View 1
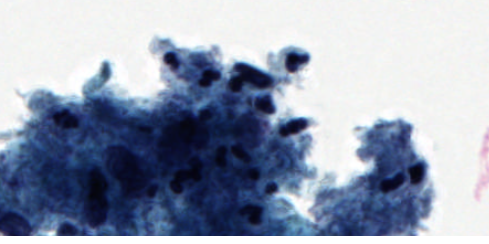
Cervical cytology, Papanicolaou stain.
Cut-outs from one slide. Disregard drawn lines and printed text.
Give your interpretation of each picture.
The finding here is polymorphonuclear neutrophil(s).
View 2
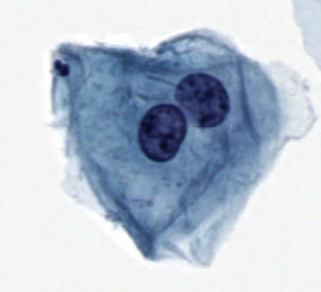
Read as ASC-US.
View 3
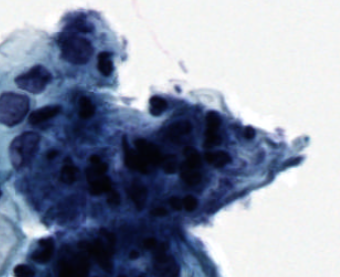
Polymorphonuclear neutrophil(s).
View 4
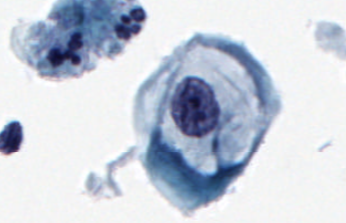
Low-grade squamous intraepithelial lesion (LSIL). Category: epithelial cell abnormality, squamous.
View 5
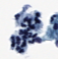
Interpretation: polymorphonuclear neutrophil(s).
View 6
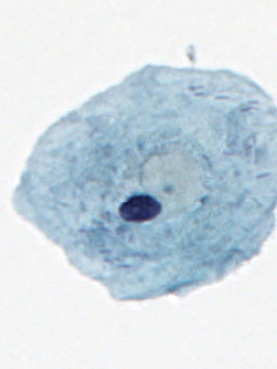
Intermediate squamous cell(s).
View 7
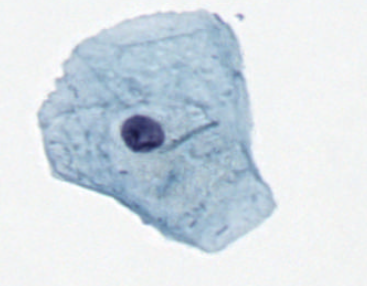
Interpretation: intermediate squamous cell(s).
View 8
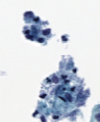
Interpretation: polymorphonuclear neutrophil(s).